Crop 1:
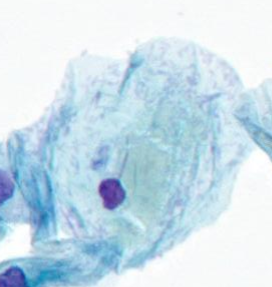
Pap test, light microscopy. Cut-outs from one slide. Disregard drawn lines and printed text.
Finding: superficial squamous cell(s)
Category: normal cellular component
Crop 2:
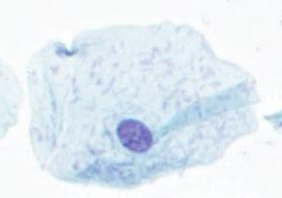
Finding: atypical squamous cells of undetermined significance (ASC-US)
Category: epithelial cell abnormality, squamous
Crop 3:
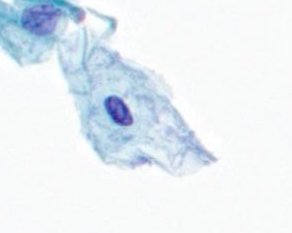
Finding: atypical squamous cells of undetermined significance (ASC-US)
Category: epithelial cell abnormality, squamous
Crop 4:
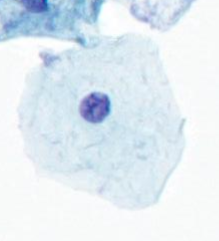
Finding: atypical squamous cells of undetermined significance (ASC-US)
Category: epithelial cell abnormality, squamous
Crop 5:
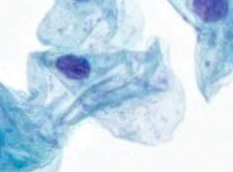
Finding: low-grade squamous intraepithelial lesion (LSIL)
Category: epithelial cell abnormality, squamous
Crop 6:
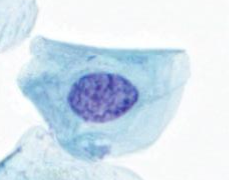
Finding: low-grade squamous intraepithelial lesion (LSIL)
Category: epithelial cell abnormality, squamous
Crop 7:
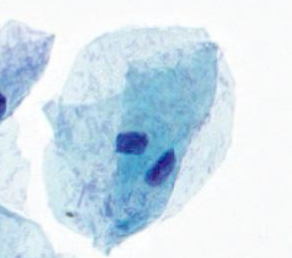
Finding: atypical squamous cells of undetermined significance (ASC-US)
Category: epithelial cell abnormality, squamous
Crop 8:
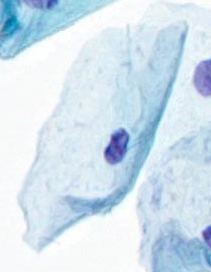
Finding: atypical squamous cells of undetermined significance (ASC-US)
Category: epithelial cell abnormality, squamous